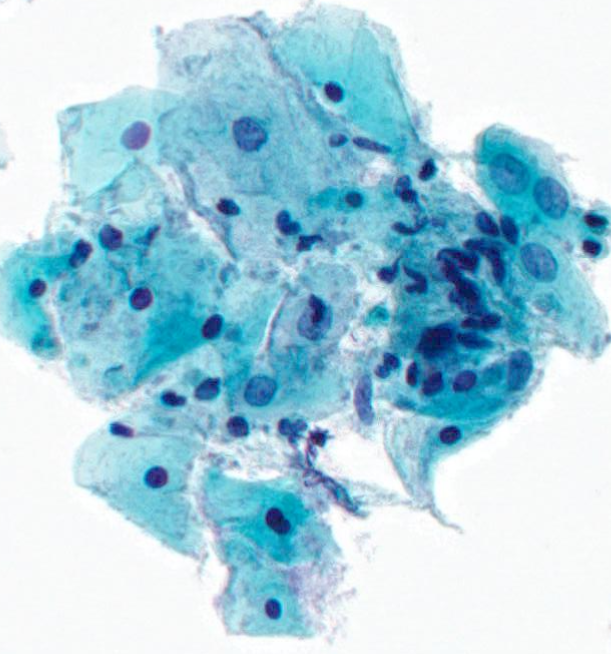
Papanicolaou-stained cervical cytology.
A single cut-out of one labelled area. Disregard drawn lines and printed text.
Read as Gardnerella vaginalis.